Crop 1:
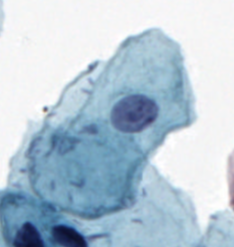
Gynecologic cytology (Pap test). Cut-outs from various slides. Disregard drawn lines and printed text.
Interpretation: intermediate squamous cell(s).
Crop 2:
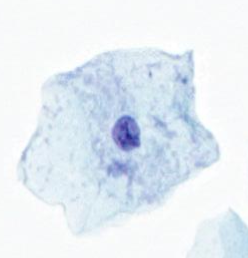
Atypical squamous cells of undetermined significance (ASC-US). Category: epithelial cell abnormality, squamous.
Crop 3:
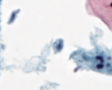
The finding here is Trichomonas vaginalis.
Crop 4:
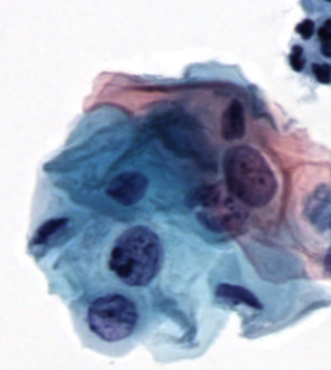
Interpretation: low-grade squamous intraepithelial lesion (LSIL).
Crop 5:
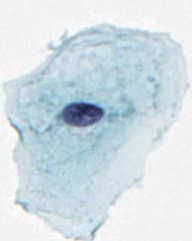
Intermediate squamous cell(s). Category: normal cellular component.